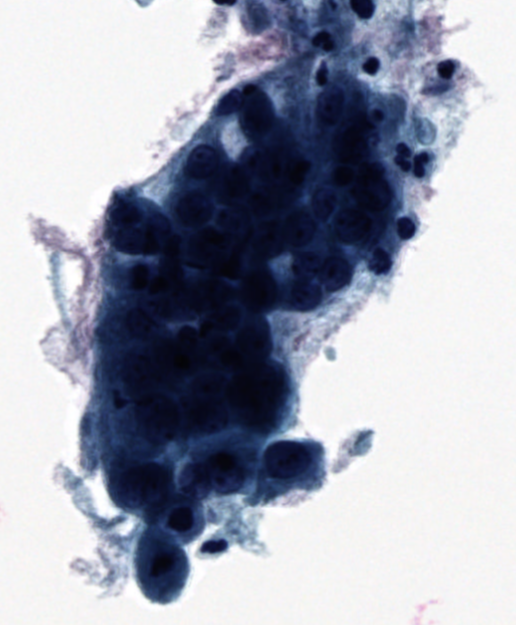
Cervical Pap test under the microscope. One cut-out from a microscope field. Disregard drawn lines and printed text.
Endocervical glandular cell(s).